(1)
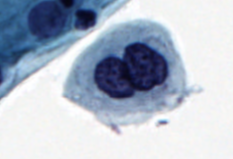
Gynecologic cytology (Pap test).
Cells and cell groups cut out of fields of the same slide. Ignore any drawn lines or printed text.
Interpretation: ASC-H.
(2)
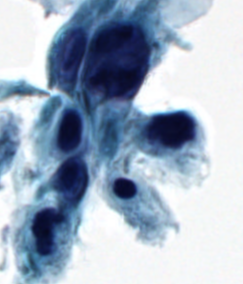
The finding here is ASC-H.
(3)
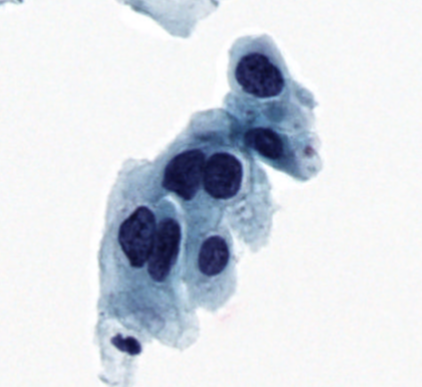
Seen here: ASC-H (category: epithelial cell abnormality, squamous).
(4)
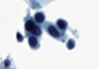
Interpretation: ASC-H.
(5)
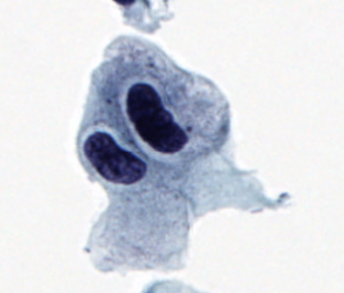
ASC-H. Category: epithelial cell abnormality, squamous.